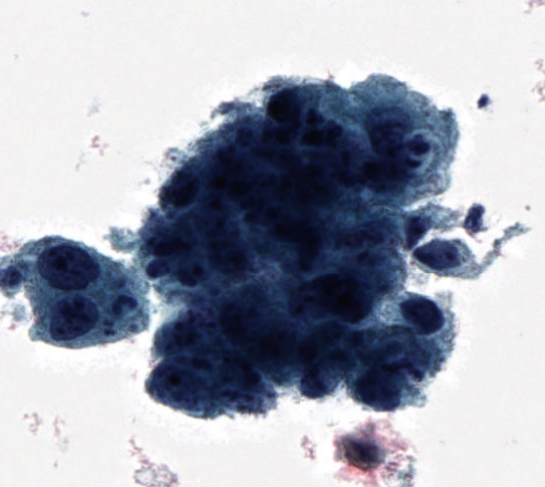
Cervical cytology, Papanicolaou stain.
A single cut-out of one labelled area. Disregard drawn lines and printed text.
This shows HSIL.